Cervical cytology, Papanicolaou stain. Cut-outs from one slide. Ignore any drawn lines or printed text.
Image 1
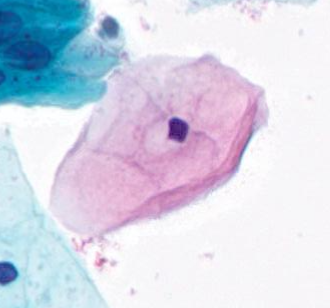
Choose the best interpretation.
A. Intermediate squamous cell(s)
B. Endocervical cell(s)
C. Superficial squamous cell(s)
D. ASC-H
C. Superficial squamous cell(s)
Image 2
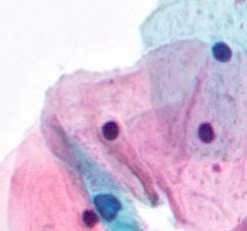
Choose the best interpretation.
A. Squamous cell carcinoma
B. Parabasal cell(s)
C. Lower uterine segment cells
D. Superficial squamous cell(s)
D. Superficial squamous cell(s)
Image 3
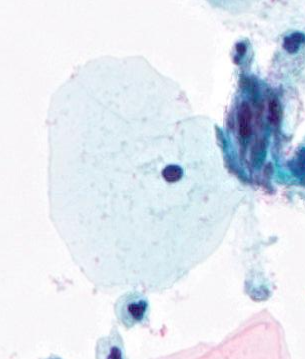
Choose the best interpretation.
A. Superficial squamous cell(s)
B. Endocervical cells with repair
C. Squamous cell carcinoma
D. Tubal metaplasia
A. Superficial squamous cell(s)